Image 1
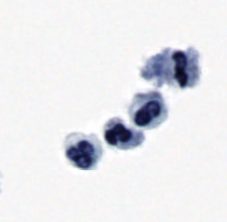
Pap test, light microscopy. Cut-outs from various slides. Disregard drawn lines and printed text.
Finding: polymorphonuclear neutrophil(s)
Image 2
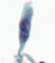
Finding: endocervical cells with repair
Category: non-neoplastic finding